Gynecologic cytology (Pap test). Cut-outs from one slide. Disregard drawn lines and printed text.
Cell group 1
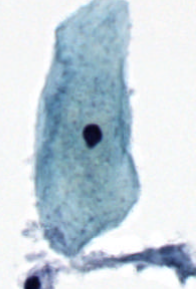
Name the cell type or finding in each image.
Interpretation: superficial squamous cell(s).
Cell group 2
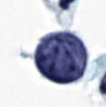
This shows atypical squamous cells, cannot exclude HSIL (ASC-H).
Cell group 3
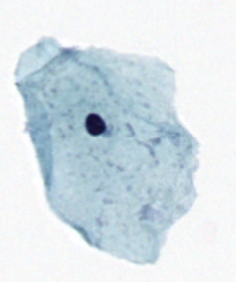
The finding here is superficial squamous cell(s).
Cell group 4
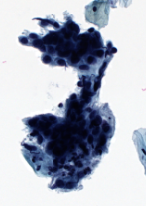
This shows HSIL.